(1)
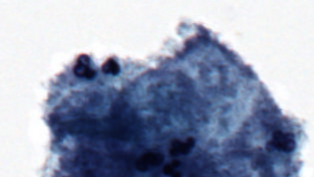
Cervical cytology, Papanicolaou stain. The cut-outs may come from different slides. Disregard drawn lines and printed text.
Finding: shift in flora suggestive of bacterial vaginosis
Category: organism
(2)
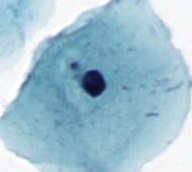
Finding: superficial squamous cell(s)
Category: normal cellular component
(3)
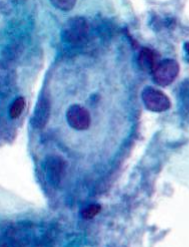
Finding: shift in flora suggestive of bacterial vaginosis
Category: organism